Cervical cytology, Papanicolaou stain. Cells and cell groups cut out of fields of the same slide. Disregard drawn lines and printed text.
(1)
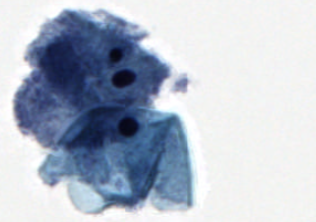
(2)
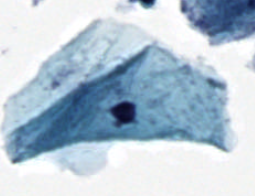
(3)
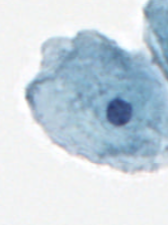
{"image_1": "Gardnerella vaginalis", "image_2": "superficial squamous cell(s)", "image_3": "intermediate squamous cell(s)"}